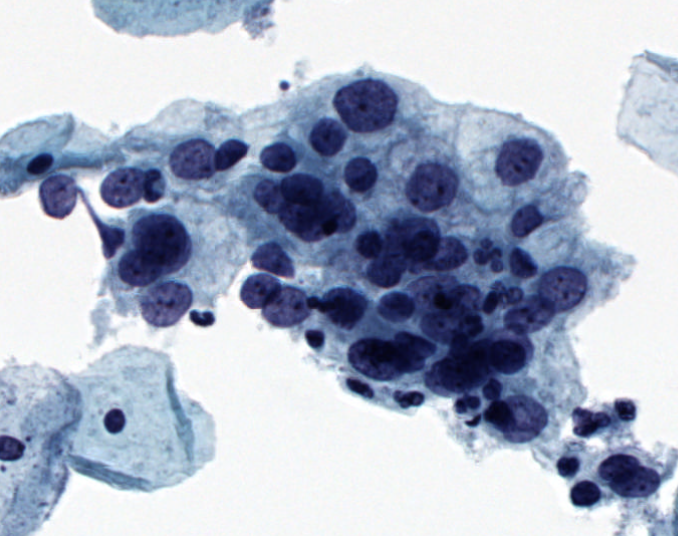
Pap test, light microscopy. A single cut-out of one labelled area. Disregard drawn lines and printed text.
Read as low-grade squamous intraepithelial lesion (LSIL).